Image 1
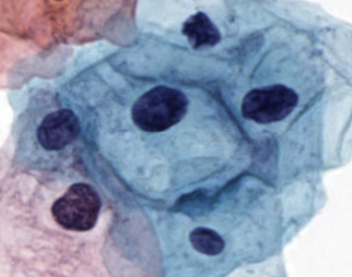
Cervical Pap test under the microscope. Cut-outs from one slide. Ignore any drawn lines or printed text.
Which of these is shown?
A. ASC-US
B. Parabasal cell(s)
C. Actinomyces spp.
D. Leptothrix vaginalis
A. ASC-US
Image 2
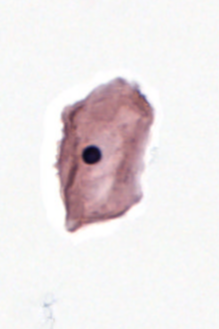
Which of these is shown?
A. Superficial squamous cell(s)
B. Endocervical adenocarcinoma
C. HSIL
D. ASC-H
A. Superficial squamous cell(s)